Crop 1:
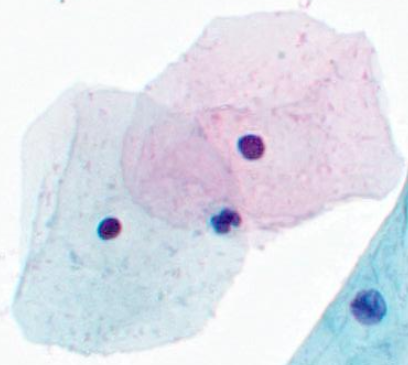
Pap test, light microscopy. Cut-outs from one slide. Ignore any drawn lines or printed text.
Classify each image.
Seen here: superficial squamous cell(s) (category: normal cellular component).
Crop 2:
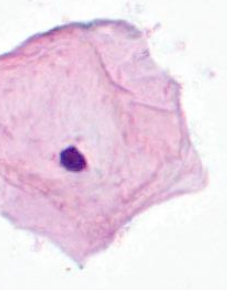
Superficial squamous cell(s).
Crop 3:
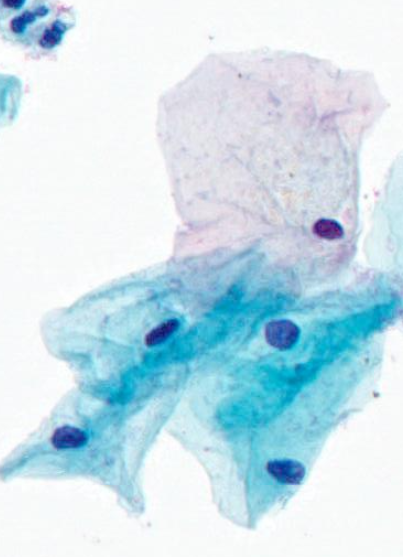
Seen here: superficial squamous cell(s) (category: normal cellular component).
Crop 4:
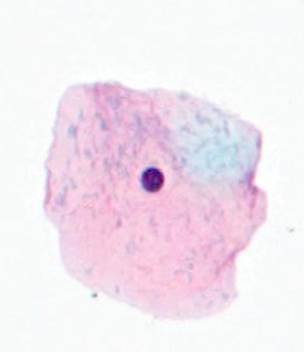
Seen here: superficial squamous cell(s) (category: normal cellular component).
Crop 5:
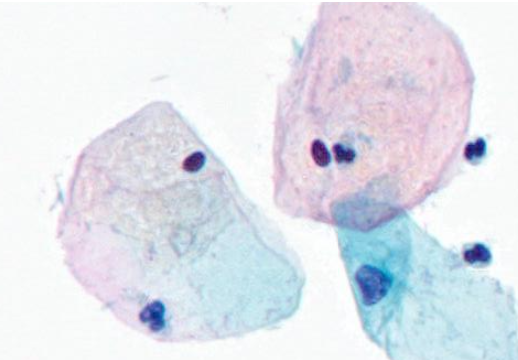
Superficial squamous cell(s).
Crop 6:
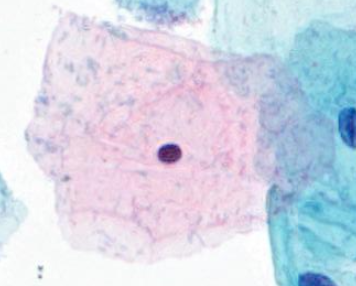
Interpretation: superficial squamous cell(s).
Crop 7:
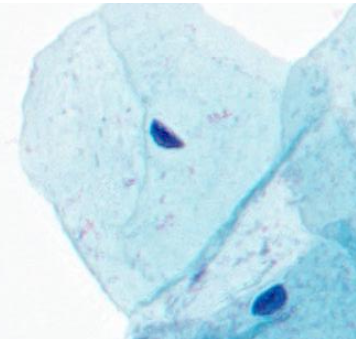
Superficial squamous cell(s). Category: normal cellular component.
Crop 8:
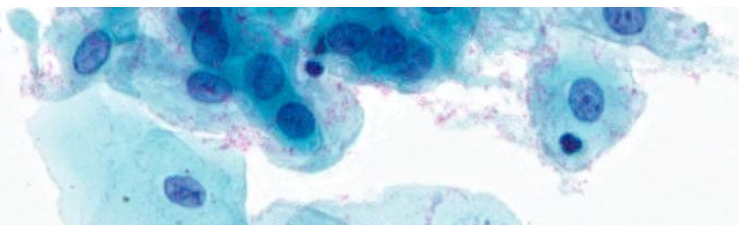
This shows squamous metaplasia.